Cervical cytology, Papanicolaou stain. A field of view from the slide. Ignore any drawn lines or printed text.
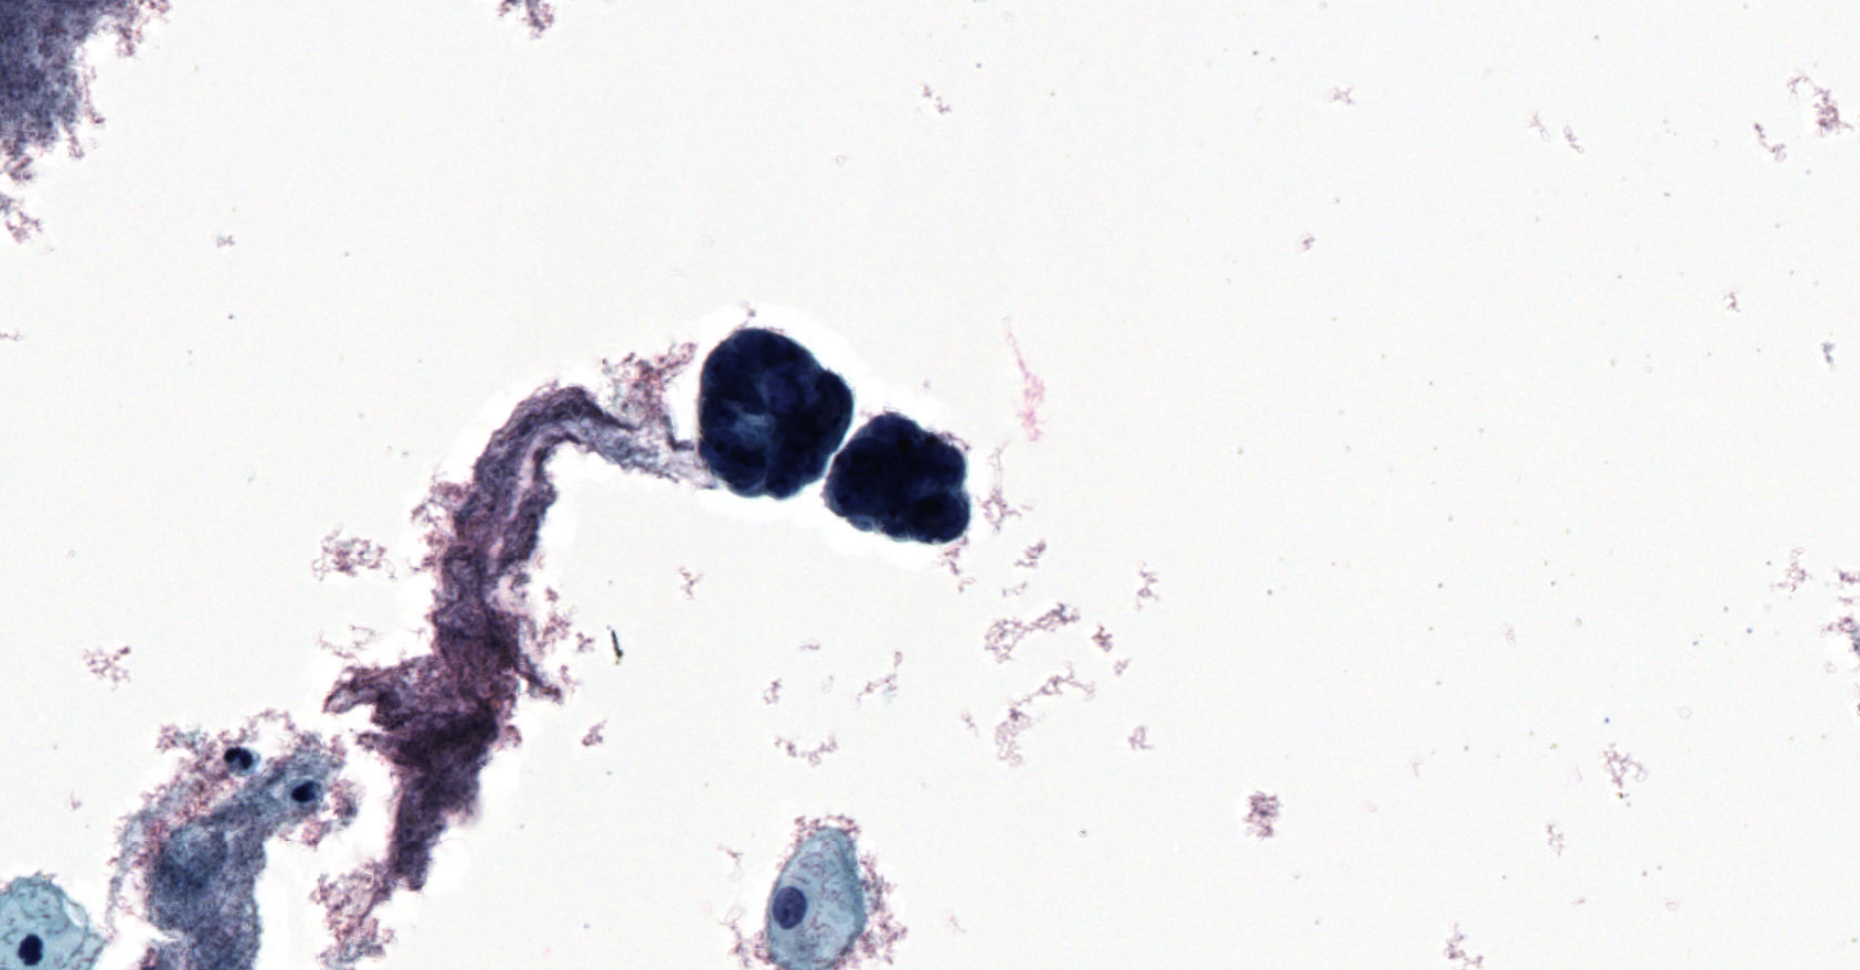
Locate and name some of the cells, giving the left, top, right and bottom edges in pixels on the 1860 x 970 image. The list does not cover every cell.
1. Endocervical adenocarcinoma: left=640, top=289, right=1029, bottom=578
2. Intermediate squamous cell(s): left=701, top=777, right=973, bottom=965